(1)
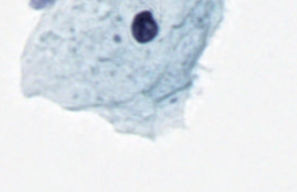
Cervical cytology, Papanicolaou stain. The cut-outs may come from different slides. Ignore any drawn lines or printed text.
Finding: superficial squamous cell(s)
Category: normal cellular component
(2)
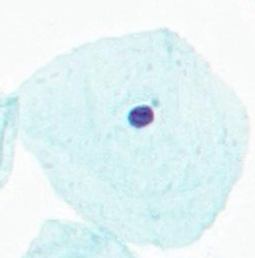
Finding: superficial squamous cell(s)
Category: normal cellular component
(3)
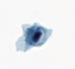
Finding: ASC-US
Category: epithelial cell abnormality, squamous